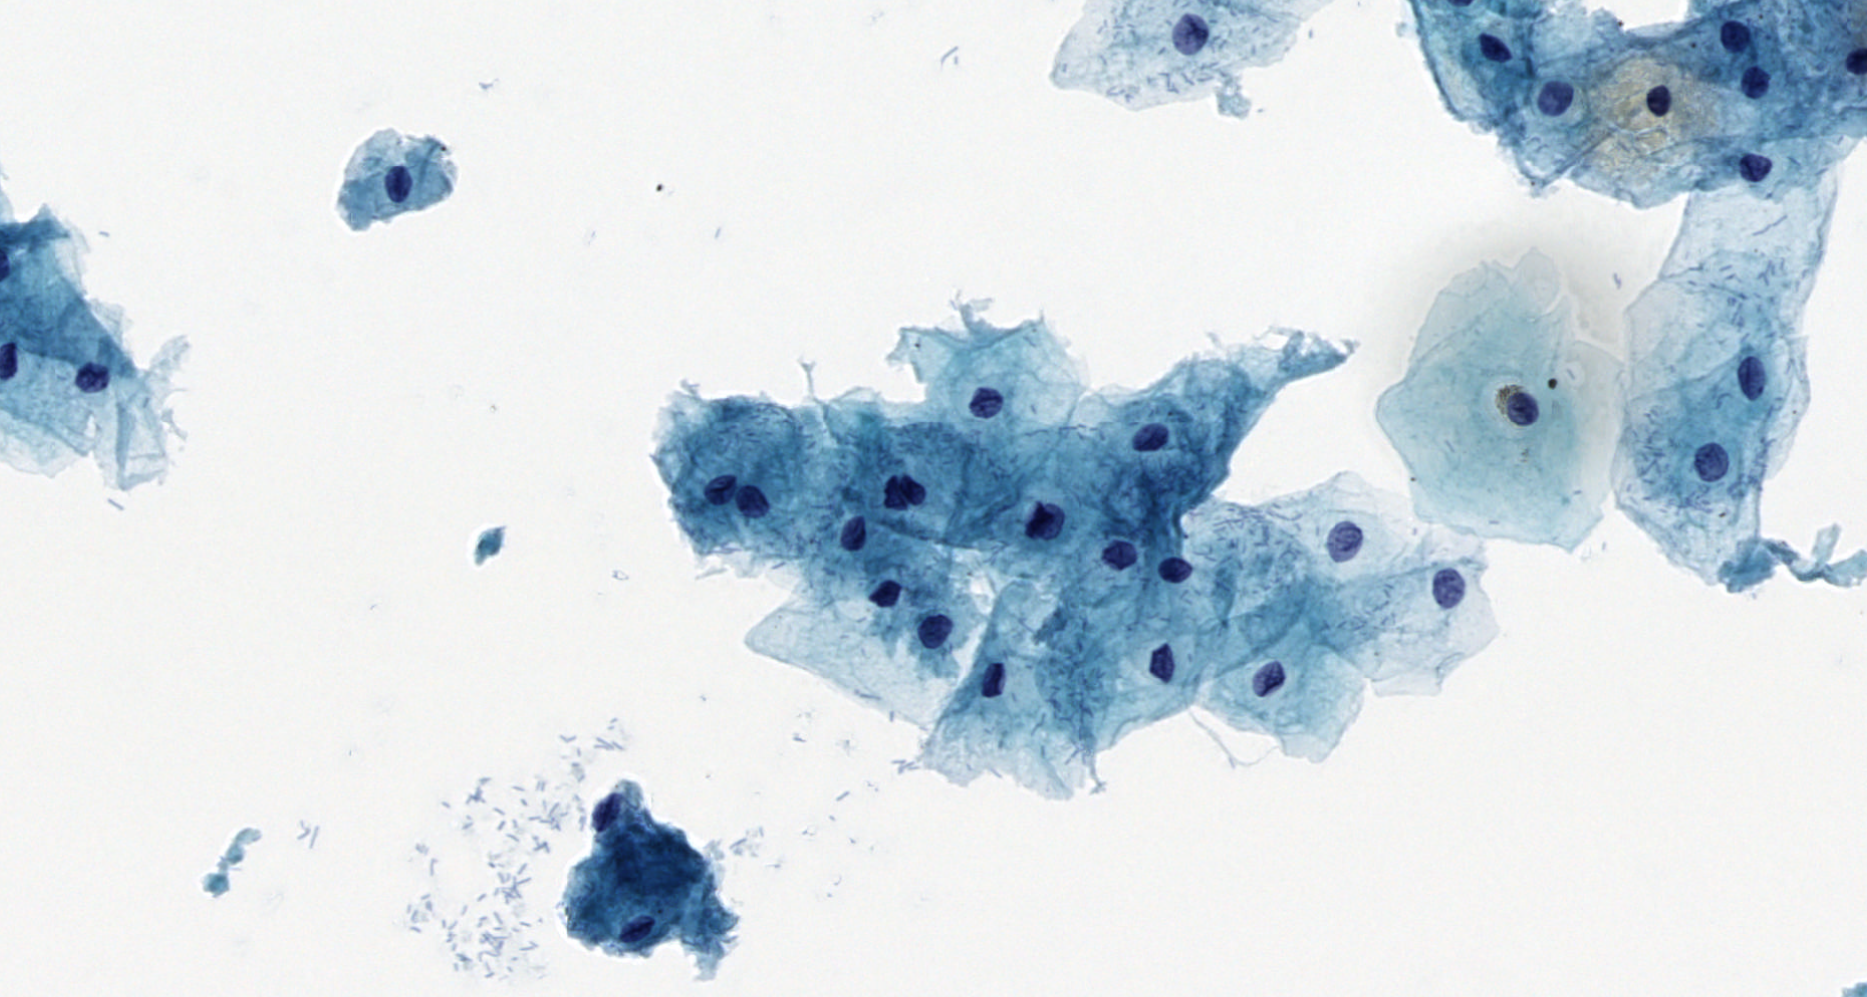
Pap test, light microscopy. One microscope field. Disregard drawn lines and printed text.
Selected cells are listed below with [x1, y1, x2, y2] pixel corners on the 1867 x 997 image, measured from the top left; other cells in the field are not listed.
- [622, 215, 1669, 809]: intermediate squamous cell(s)